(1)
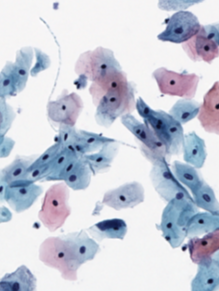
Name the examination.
Papanicolaou-stained cervical cytology.
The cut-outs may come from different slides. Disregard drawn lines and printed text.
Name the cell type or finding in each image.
This shows fungal organisms morphologically consistent with Candida spp.
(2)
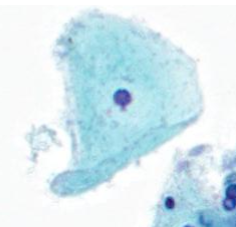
This shows superficial squamous cell(s).
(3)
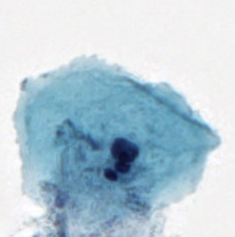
The finding here is intermediate squamous cell(s).